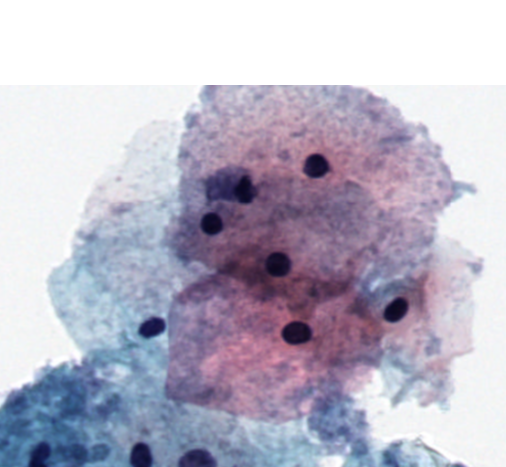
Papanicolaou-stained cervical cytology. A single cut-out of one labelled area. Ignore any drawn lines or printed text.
Finding: shift in flora suggestive of bacterial vaginosis
Category: organism